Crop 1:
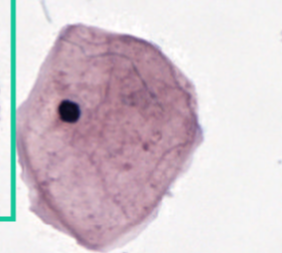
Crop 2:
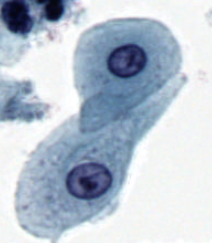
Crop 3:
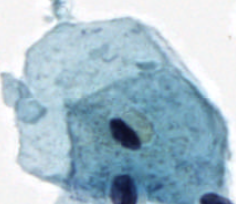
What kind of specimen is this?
Cervical Pap test under the microscope.
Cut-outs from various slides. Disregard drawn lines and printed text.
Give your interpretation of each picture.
Crop 1: superficial squamous cell(s)
Crop 2: squamous metaplasia
Crop 3: intermediate squamous cell(s)